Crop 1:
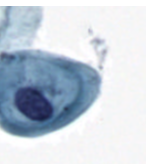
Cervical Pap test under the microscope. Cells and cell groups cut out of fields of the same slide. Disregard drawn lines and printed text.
{"finding": "ASC-US", "category": "epithelial cell abnormality, squamous"}
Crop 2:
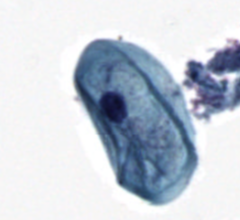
{"finding": "intermediate squamous cell(s)", "category": "normal cellular component"}
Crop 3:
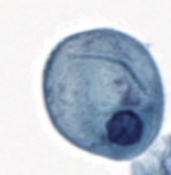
{"finding": "squamous metaplasia", "category": "non-neoplastic finding"}